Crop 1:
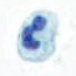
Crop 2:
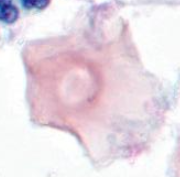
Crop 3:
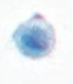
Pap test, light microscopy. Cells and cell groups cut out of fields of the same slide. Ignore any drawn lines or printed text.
Crop 1: polymorphonuclear neutrophil(s)
Crop 2: keratotic change
Crop 3: Trichomonas vaginalis